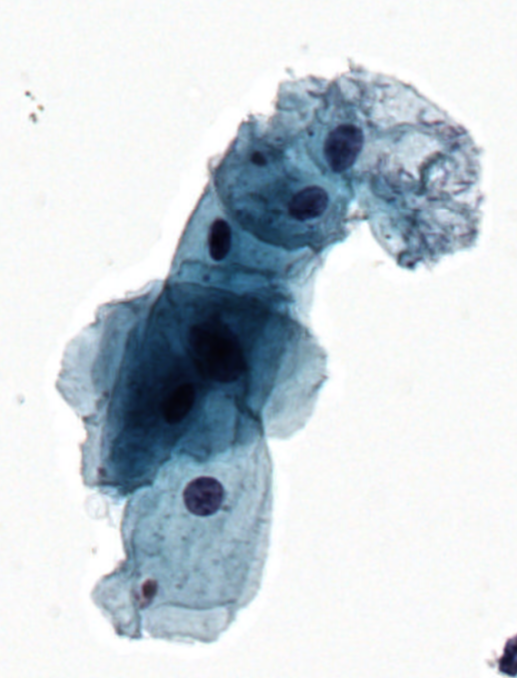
Cervical Pap test under the microscope.
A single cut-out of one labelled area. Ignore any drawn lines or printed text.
Intermediate squamous cell(s).